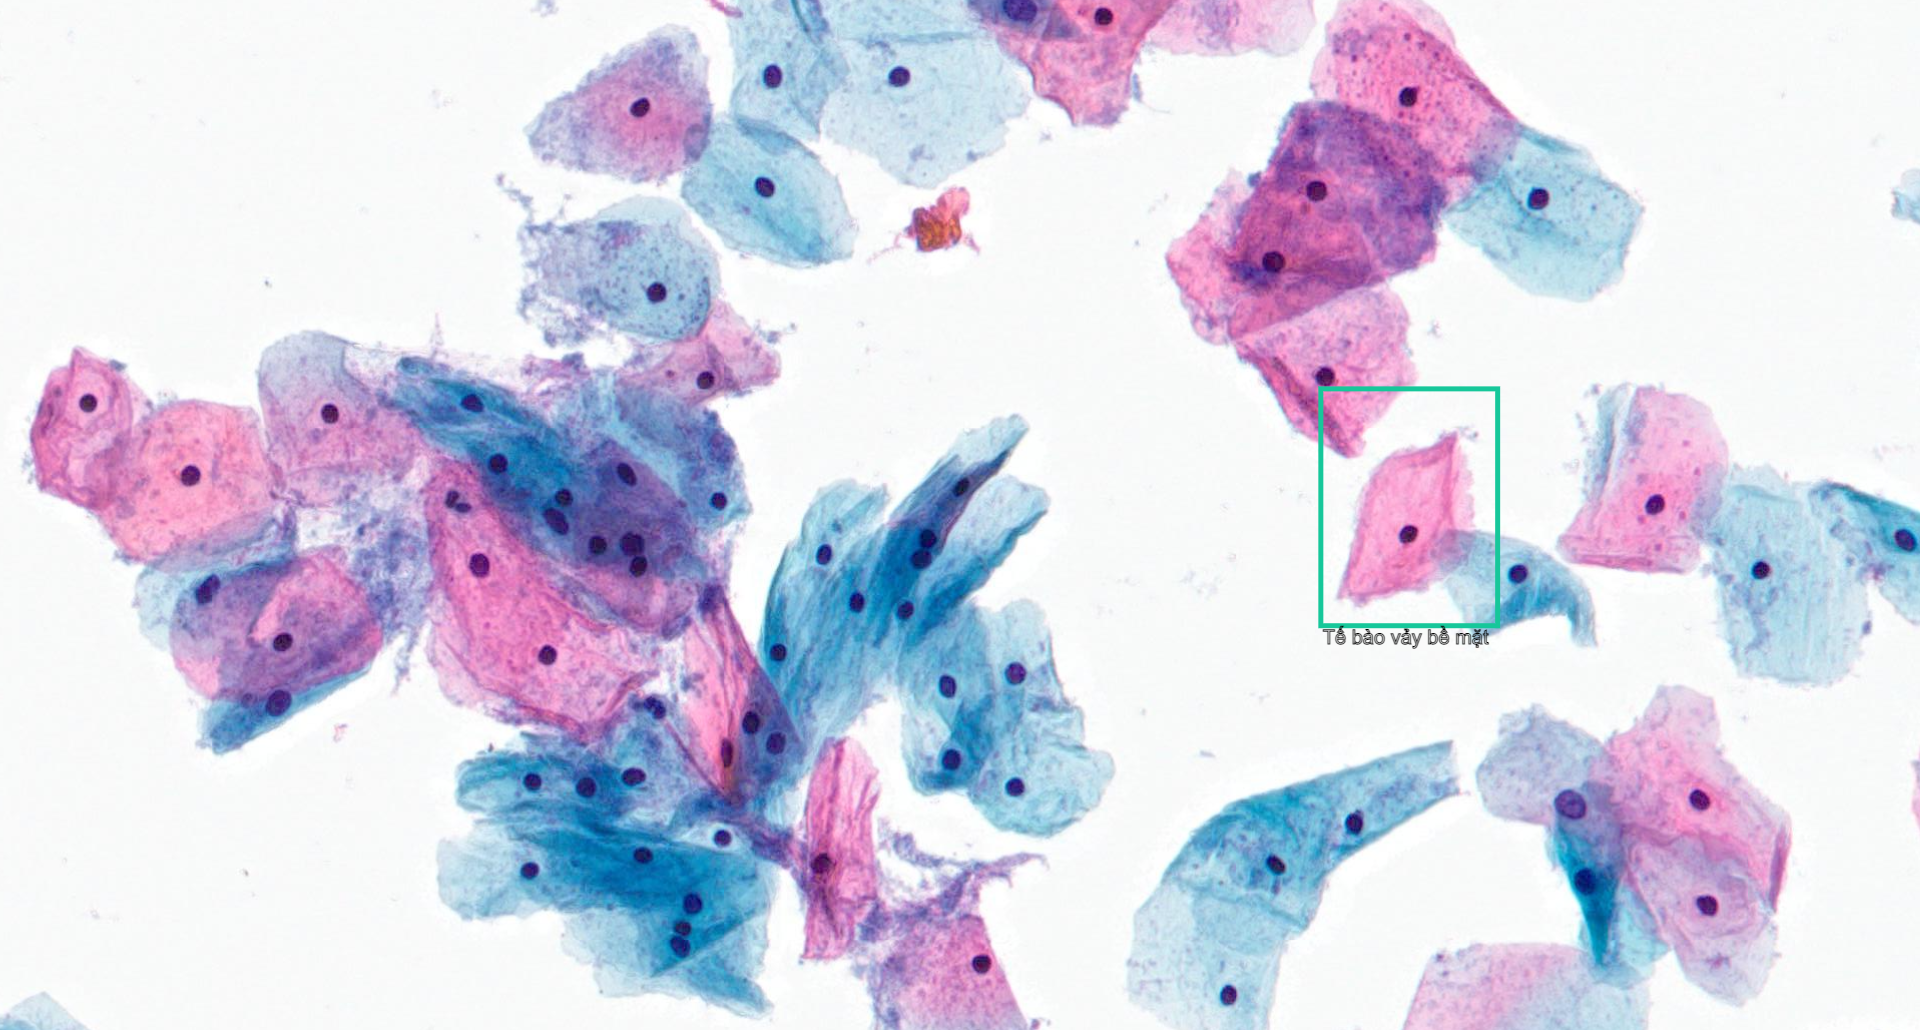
Papanicolaou-stained cervical cytology.
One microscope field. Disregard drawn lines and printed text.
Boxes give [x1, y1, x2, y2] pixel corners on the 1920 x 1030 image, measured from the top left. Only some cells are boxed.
- [674, 102, 884, 301]: superficial squamous cell(s)
- [1321, 389, 1498, 626]: superficial squamous cell(s)
- [1431, 108, 1707, 322]: superficial squamous cell(s)
- [1538, 353, 1754, 616]: superficial squamous cell(s)